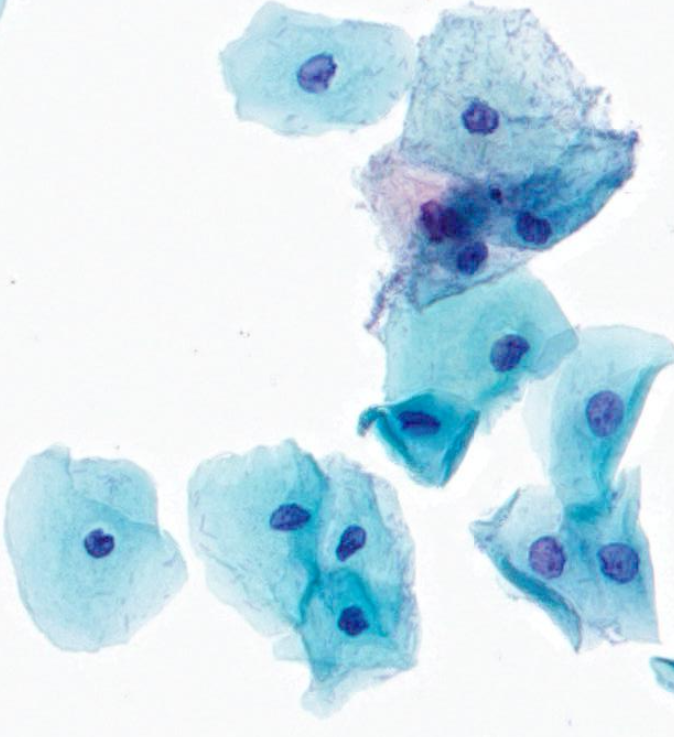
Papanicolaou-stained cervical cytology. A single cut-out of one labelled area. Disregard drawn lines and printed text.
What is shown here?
Interpretation: intermediate squamous cell(s).